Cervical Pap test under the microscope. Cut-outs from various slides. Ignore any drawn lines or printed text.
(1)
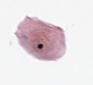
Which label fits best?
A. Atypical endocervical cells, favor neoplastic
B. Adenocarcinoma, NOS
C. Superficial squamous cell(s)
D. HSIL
C. Superficial squamous cell(s)
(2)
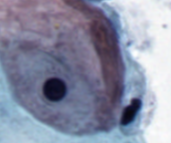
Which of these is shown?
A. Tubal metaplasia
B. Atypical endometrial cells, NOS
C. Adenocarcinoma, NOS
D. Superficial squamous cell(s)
D. Superficial squamous cell(s)